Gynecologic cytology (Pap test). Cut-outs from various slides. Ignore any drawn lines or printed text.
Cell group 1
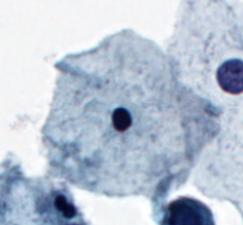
Finding: superficial squamous cell(s)
Category: normal cellular component
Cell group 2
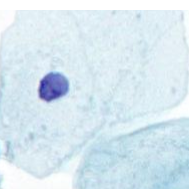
Finding: intermediate squamous cell(s)
Category: normal cellular component
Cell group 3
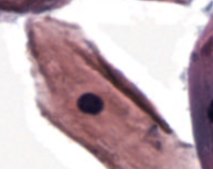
Finding: superficial squamous cell(s)
Category: normal cellular component